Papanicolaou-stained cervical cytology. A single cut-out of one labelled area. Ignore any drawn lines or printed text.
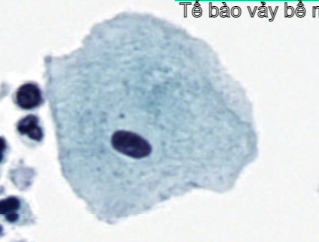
Interpretation: intermediate squamous cell(s).